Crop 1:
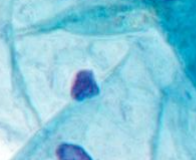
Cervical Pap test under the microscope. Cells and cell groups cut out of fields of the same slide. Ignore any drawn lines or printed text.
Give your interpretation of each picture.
Read as intermediate squamous cell(s).
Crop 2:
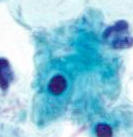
This shows intermediate squamous cell(s).
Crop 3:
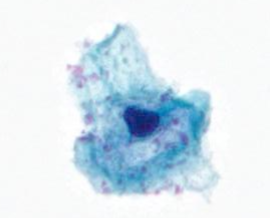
Read as atypical squamous cells of undetermined significance (ASC-US).
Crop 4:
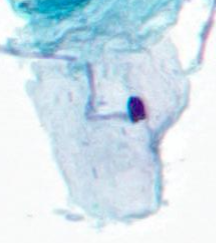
Seen here: Candida spp. (category: organism).
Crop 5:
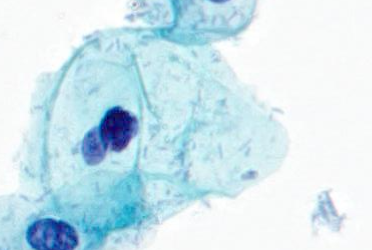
Superficial squamous cell(s).
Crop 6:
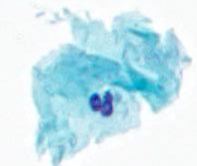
Superficial squamous cell(s).
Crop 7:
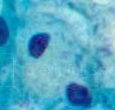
Read as superficial squamous cell(s).
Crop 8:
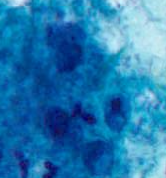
The finding here is shift in flora suggestive of bacterial vaginosis.